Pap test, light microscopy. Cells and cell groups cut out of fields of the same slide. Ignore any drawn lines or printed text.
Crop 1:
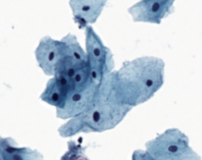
Finding: intermediate squamous cell(s)
Category: normal cellular component
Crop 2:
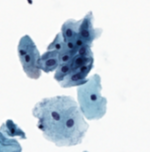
Finding: intermediate squamous cell(s)
Category: normal cellular component
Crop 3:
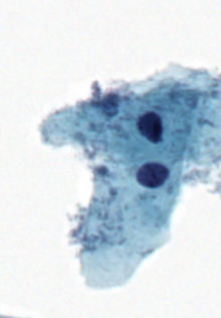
Finding: intermediate squamous cell(s)
Category: normal cellular component
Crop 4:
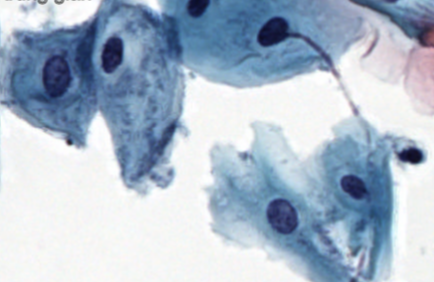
Finding: intermediate squamous cell(s)
Category: normal cellular component